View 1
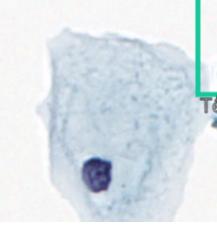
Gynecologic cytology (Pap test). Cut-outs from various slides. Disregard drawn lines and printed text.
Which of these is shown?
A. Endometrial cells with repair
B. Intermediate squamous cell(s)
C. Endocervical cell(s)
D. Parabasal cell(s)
B. Intermediate squamous cell(s)
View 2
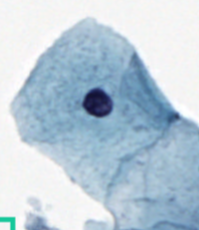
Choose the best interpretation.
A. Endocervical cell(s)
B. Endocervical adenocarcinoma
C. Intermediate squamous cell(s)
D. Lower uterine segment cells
C. Intermediate squamous cell(s)
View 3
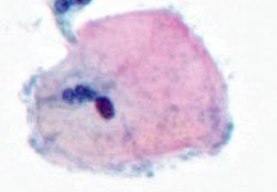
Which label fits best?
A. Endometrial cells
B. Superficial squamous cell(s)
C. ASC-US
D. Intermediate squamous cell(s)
B. Superficial squamous cell(s)